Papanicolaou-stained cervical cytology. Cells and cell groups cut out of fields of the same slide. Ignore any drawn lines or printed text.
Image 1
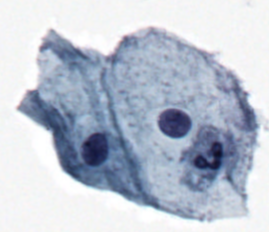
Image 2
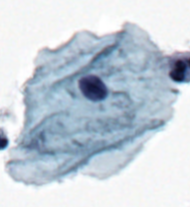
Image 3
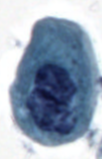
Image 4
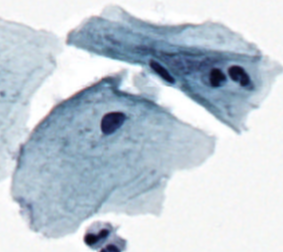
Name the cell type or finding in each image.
Image 1: intermediate squamous cell(s)
Image 2: intermediate squamous cell(s)
Image 3: HSIL
Image 4: superficial squamous cell(s)